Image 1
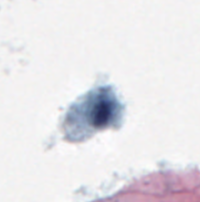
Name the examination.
Papanicolaou-stained cervical cytology.
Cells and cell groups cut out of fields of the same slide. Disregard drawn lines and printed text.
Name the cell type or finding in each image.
Seen here: Trichomonas vaginalis (category: organism).
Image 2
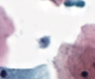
Read as Trichomonas vaginalis.
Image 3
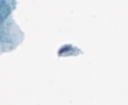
Trichomonas vaginalis. Category: organism.